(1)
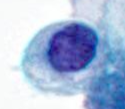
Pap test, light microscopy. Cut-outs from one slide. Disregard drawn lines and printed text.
High-grade squamous intraepithelial lesion (HSIL). Category: epithelial cell abnormality, squamous.
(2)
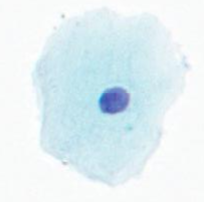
This shows intermediate squamous cell(s).
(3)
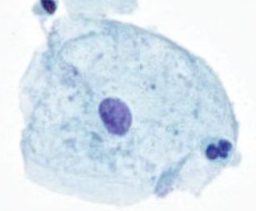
This shows intermediate squamous cell(s).